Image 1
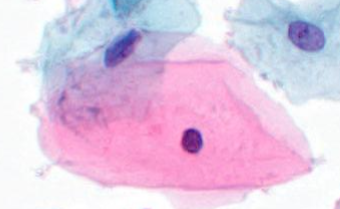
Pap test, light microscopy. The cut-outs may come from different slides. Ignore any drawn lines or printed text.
Finding: superficial squamous cell(s)
Category: normal cellular component
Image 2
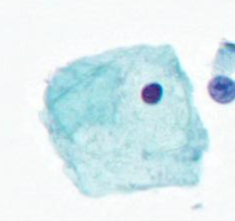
Finding: superficial squamous cell(s)
Category: normal cellular component